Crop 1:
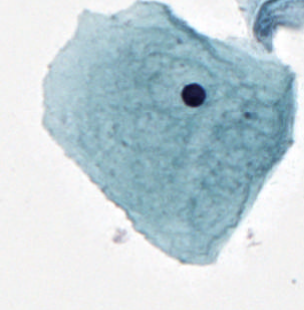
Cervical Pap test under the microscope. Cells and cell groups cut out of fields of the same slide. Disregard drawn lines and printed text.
Seen here: superficial squamous cell(s) (category: normal cellular component).
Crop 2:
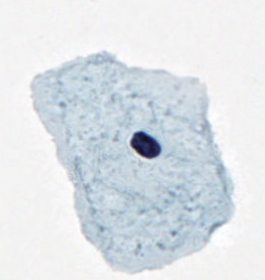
Read as superficial squamous cell(s).
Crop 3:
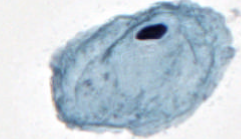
Seen here: superficial squamous cell(s) (category: normal cellular component).
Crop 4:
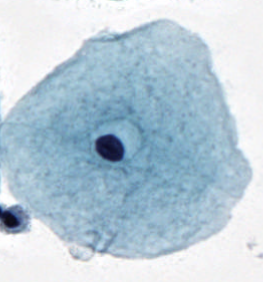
Superficial squamous cell(s). Category: normal cellular component.
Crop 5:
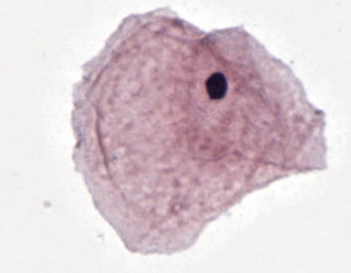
Read as superficial squamous cell(s).
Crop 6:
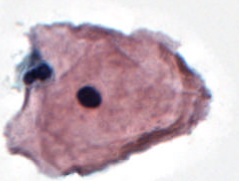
The finding here is superficial squamous cell(s).